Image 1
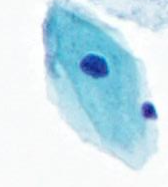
Pap test, light microscopy.
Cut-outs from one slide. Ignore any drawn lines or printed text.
Intermediate squamous cell(s). Category: normal cellular component.
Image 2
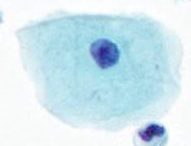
Intermediate squamous cell(s). Category: normal cellular component.